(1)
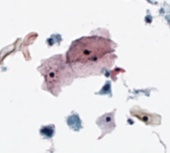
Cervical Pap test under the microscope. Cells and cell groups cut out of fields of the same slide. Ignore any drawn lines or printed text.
Finding: superficial squamous cell(s)
Category: normal cellular component
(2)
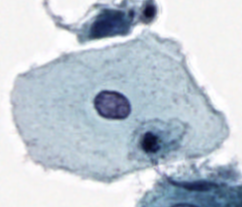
Finding: intermediate squamous cell(s)
Category: normal cellular component
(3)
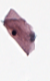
Finding: superficial squamous cell(s)
Category: normal cellular component
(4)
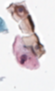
Finding: superficial squamous cell(s)
Category: normal cellular component
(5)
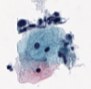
Finding: superficial squamous cell(s)
Category: normal cellular component